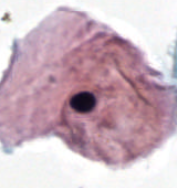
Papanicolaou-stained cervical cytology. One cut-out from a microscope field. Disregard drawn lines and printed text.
Finding: superficial squamous cell(s)
Category: normal cellular component